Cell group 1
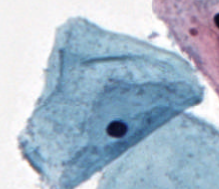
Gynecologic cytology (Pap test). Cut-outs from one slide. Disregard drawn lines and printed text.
Seen here: superficial squamous cell(s) (category: normal cellular component).
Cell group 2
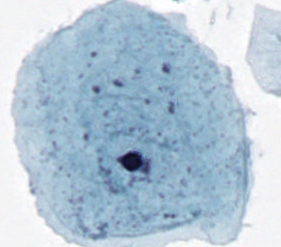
This shows superficial squamous cell(s).
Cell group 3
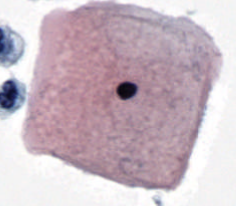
Superficial squamous cell(s). Category: normal cellular component.
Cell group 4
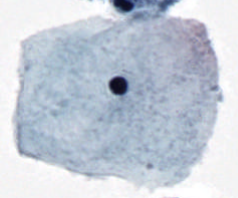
Interpretation: superficial squamous cell(s).
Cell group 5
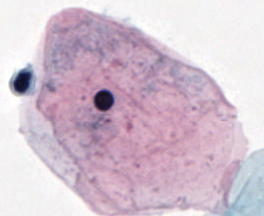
This shows superficial squamous cell(s).
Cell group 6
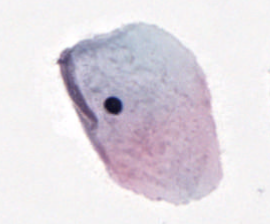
Superficial squamous cell(s). Category: normal cellular component.
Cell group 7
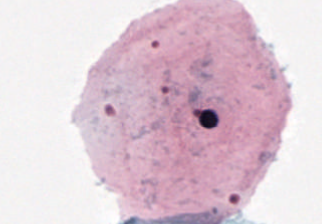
The finding here is superficial squamous cell(s).
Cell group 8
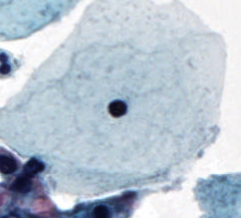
Superficial squamous cell(s).